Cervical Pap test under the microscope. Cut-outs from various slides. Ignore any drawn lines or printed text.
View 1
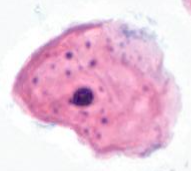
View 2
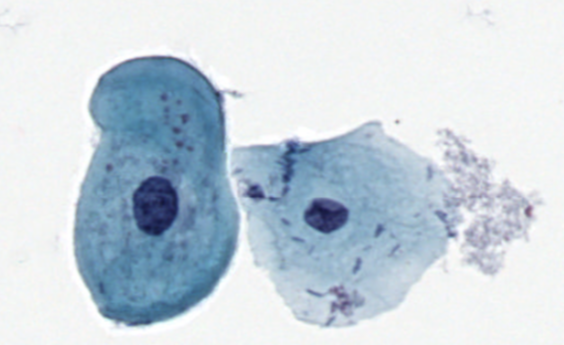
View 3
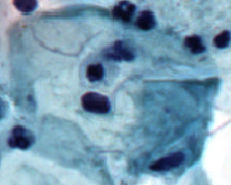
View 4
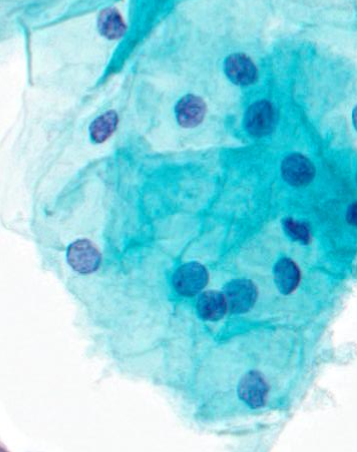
View 1: superficial squamous cell(s)
View 2: intermediate squamous cell(s)
View 3: intermediate squamous cell(s)
View 4: intermediate squamous cell(s)